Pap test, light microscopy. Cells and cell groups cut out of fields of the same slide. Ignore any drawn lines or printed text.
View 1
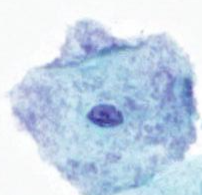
This shows shift in flora suggestive of bacterial vaginosis.
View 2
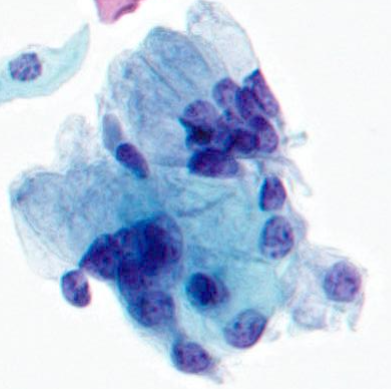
Interpretation: endocervical glandular cell(s).